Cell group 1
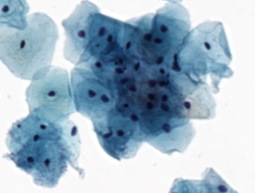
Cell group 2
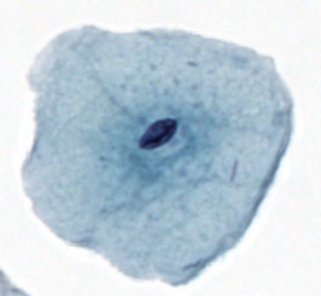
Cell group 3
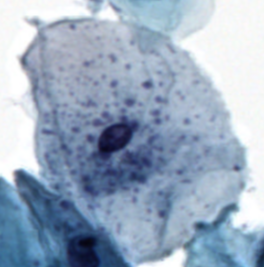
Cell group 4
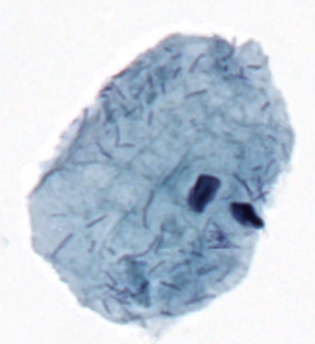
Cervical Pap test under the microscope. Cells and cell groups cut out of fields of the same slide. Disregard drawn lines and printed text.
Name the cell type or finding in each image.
Cell group 1: intermediate squamous cell(s)
Cell group 2: intermediate squamous cell(s)
Cell group 3: intermediate squamous cell(s)
Cell group 4: intermediate squamous cell(s)